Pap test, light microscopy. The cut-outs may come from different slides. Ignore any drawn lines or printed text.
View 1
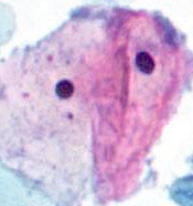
Seen here: superficial squamous cell(s) (category: normal cellular component).
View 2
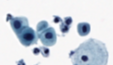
Interpretation: squamous metaplasia.
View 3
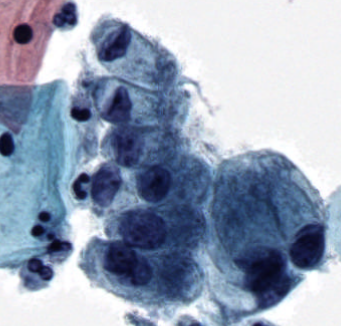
Endocervical cell(s). Category: normal cellular component.
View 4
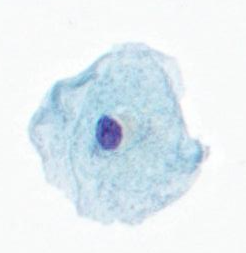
This shows intermediate squamous cell(s).
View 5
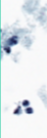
Read as polymorphonuclear neutrophil(s).